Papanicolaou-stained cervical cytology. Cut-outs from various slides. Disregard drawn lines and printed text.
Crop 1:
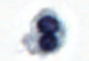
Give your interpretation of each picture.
Read as neutrophil(s).
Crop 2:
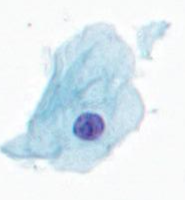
The finding here is intermediate squamous cell(s).
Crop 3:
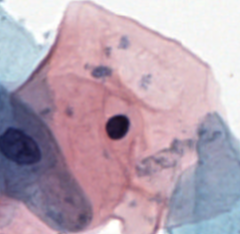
Superficial squamous cell(s). Category: normal cellular component.
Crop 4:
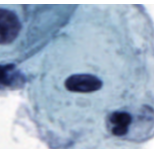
Seen here: superficial squamous cell(s) (category: normal cellular component).